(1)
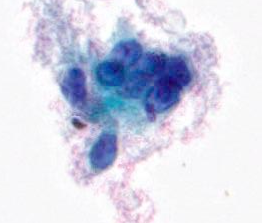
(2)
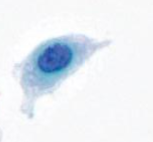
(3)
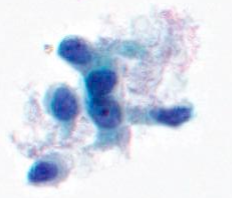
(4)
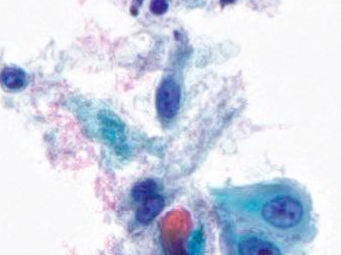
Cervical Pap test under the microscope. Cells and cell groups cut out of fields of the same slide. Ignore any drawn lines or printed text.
Image 1: high-grade squamous intraepithelial lesion (HSIL)
Image 2: ASC-H
Image 3: high-grade squamous intraepithelial lesion (HSIL)
Image 4: high-grade squamous intraepithelial lesion (HSIL)